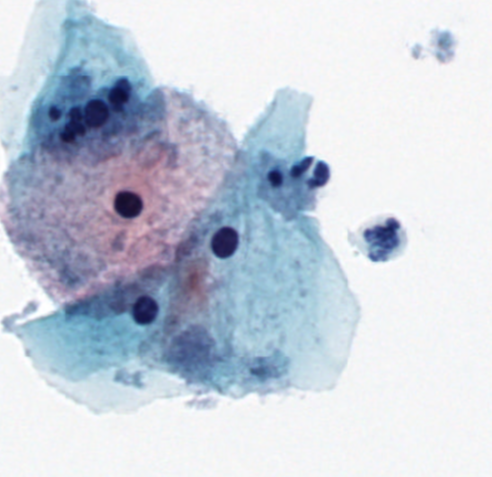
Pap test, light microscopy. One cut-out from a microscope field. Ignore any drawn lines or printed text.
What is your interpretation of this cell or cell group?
This shows shift in flora suggestive of bacterial vaginosis.